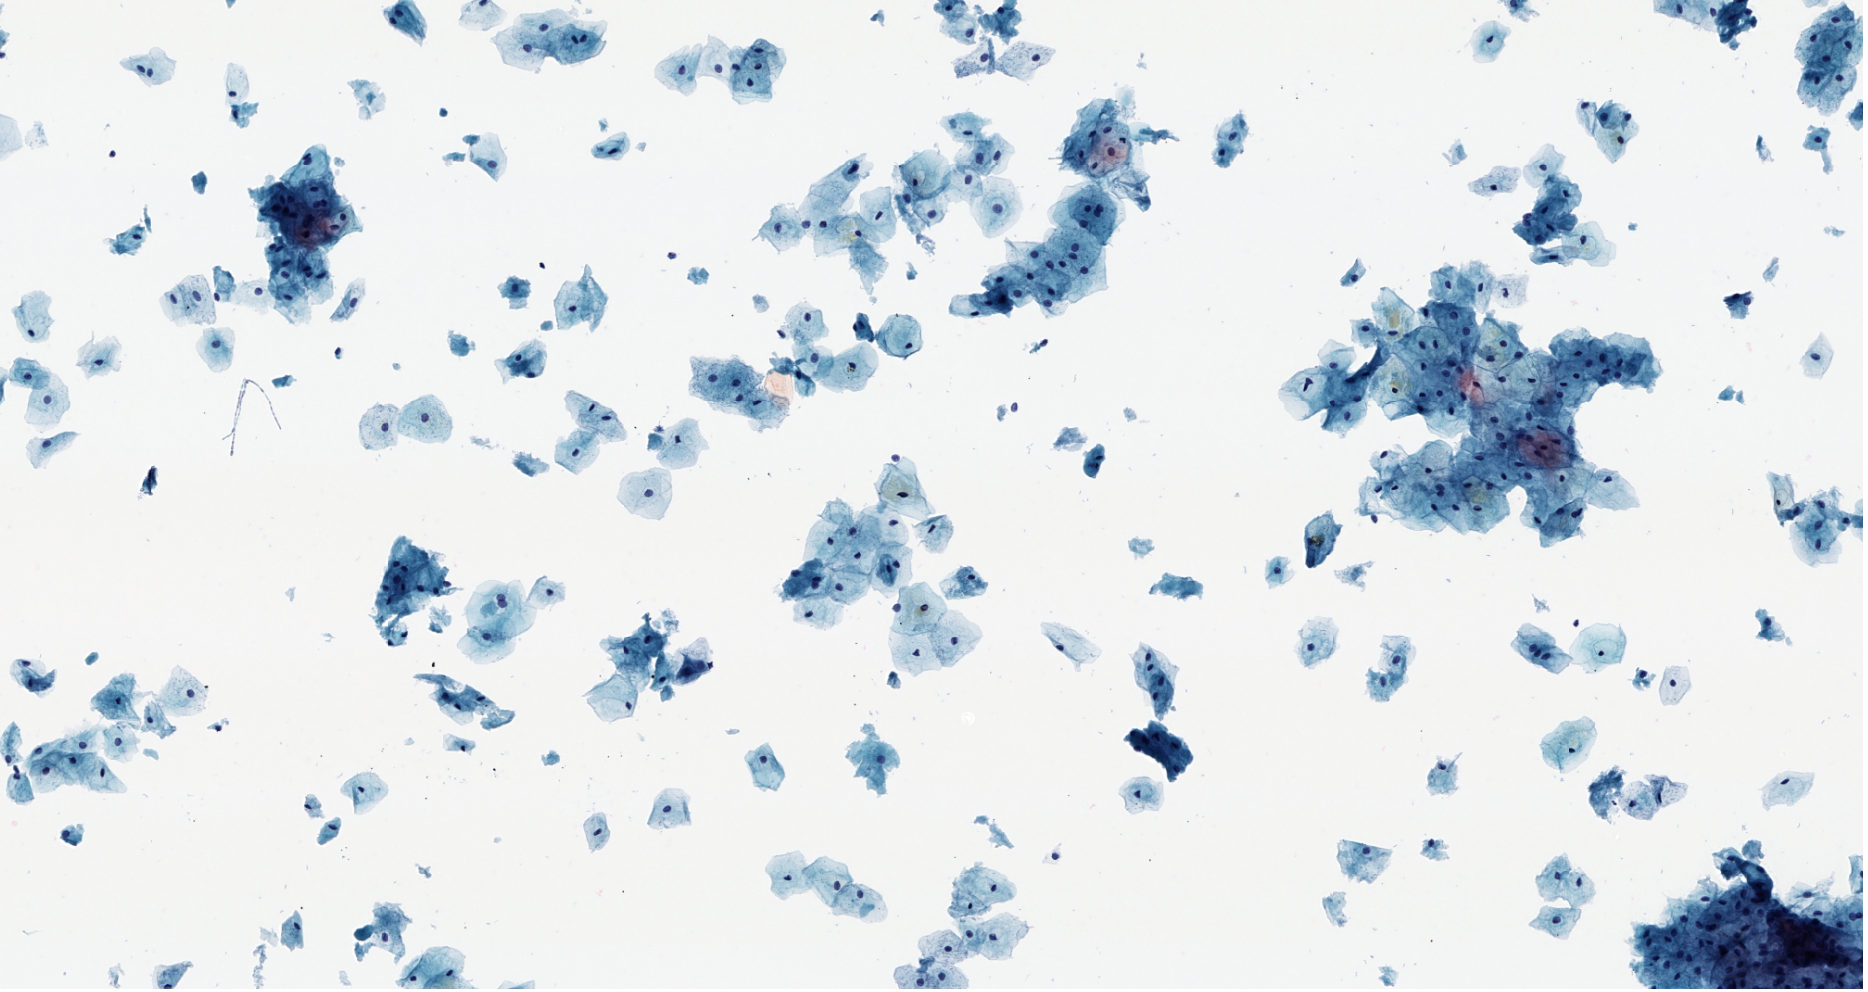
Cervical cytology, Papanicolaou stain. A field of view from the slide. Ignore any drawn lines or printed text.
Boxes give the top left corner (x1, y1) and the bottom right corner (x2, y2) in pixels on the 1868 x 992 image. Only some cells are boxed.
- x1=212, y1=357, x2=302, y2=478: fungal organisms morphologically consistent with Candida spp.
- x1=605, y1=454, x2=687, y2=541: intermediate squamous cell(s)
- x1=878, y1=567, x2=988, y2=692: superficial squamous cell(s)